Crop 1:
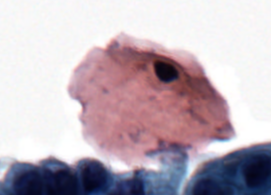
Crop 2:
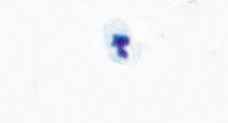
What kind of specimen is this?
Cervical Pap test under the microscope.
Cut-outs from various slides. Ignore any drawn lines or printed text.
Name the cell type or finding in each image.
Crop 1: superficial squamous cell(s)
Crop 2: polymorphonuclear neutrophil(s)